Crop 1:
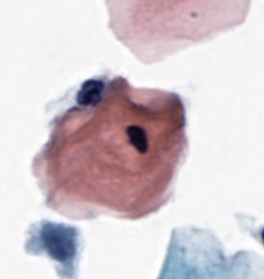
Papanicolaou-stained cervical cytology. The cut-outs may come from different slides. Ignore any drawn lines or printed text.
Finding: superficial squamous cell(s)
Category: normal cellular component
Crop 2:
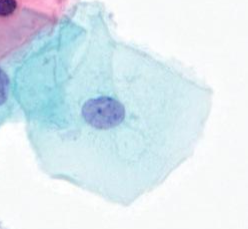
Finding: intermediate squamous cell(s)
Category: normal cellular component
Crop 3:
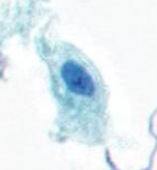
Finding: squamous metaplasia
Category: non-neoplastic finding